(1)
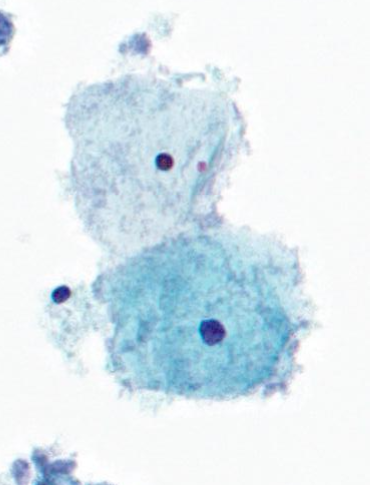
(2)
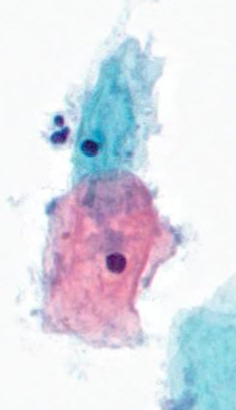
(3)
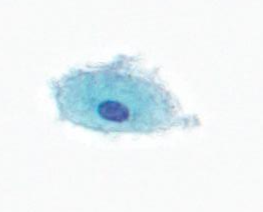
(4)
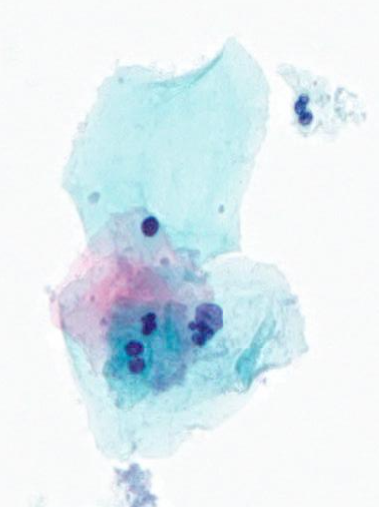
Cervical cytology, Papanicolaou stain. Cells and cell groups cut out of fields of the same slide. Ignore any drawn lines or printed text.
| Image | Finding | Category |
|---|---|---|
| 1 | Gardnerella vaginalis (shift in flora suggestive of bacterial vaginosis) | organism |
| 2 | superficial squamous cell(s) | normal cellular component |
| 3 | intermediate squamous cell(s) | normal cellular component |
| 4 | superficial squamous cell(s) | normal cellular component |